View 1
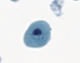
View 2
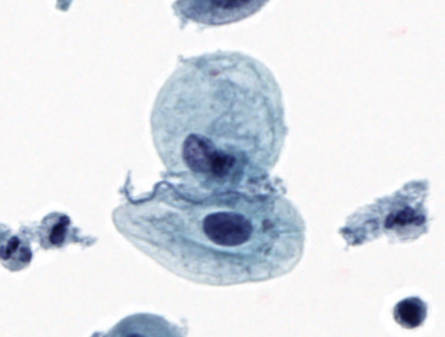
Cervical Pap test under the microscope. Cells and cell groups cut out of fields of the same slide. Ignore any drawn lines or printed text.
View 1: squamous metaplasia
View 2: squamous metaplasia